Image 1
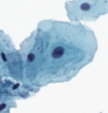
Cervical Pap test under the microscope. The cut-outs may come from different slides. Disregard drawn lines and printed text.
The finding here is intermediate squamous cell(s).
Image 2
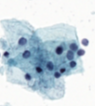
Seen here: intermediate squamous cell(s) (category: normal cellular component).